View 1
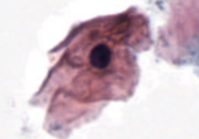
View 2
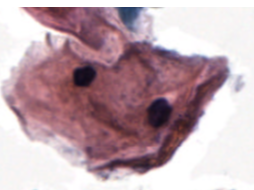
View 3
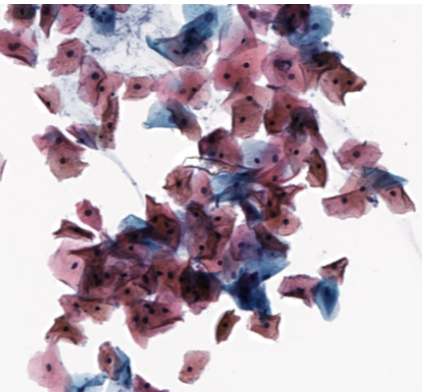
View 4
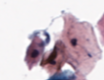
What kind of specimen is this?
Papanicolaou-stained cervical cytology.
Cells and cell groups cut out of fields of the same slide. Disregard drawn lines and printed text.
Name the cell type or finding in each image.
View 1: superficial squamous cell(s)
View 2: superficial squamous cell(s)
View 3: fungal organisms morphologically consistent with Candida spp.
View 4: fungal organisms morphologically consistent with Candida spp.